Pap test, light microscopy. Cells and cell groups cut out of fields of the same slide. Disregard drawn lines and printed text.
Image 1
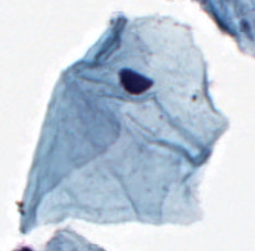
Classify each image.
Seen here: superficial squamous cell(s) (category: normal cellular component).
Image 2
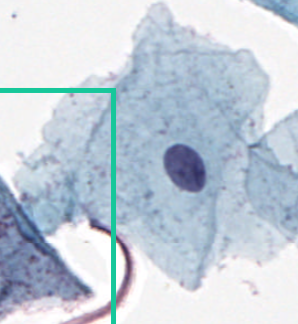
Intermediate squamous cell(s). Category: normal cellular component.
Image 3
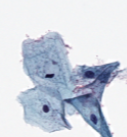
Intermediate squamous cell(s).
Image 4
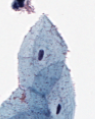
Read as intermediate squamous cell(s).
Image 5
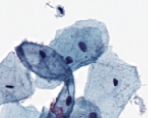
The finding here is intermediate squamous cell(s).
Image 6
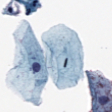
The finding here is intermediate squamous cell(s).
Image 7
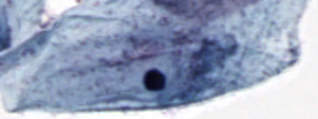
This shows intermediate squamous cell(s).
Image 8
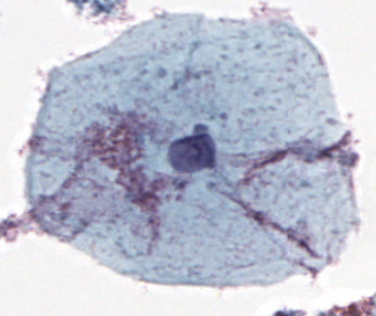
Read as intermediate squamous cell(s).